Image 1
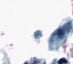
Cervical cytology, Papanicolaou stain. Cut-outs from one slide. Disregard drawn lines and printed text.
Read as Trichomonas vaginalis.
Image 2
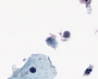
The finding here is Trichomonas vaginalis.